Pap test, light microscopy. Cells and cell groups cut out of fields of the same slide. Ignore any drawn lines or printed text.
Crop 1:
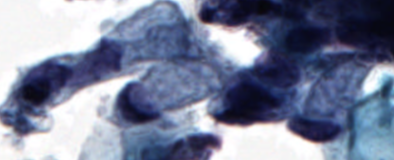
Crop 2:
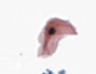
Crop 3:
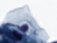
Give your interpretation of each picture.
Crop 1: endocervical glandular cell(s)
Crop 2: keratotic change
Crop 3: squamous cell(s) with a perinuclear halo